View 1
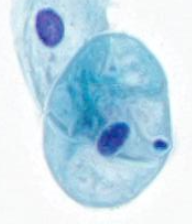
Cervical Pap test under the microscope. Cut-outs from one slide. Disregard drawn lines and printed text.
{"finding": "parabasal cell(s)", "category": "normal cellular component"}
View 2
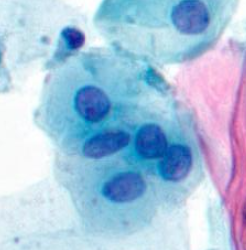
{"finding": "squamous metaplasia", "category": "non-neoplastic finding"}
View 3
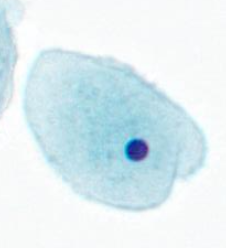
{"finding": "intermediate squamous cell(s)", "category": "normal cellular component"}
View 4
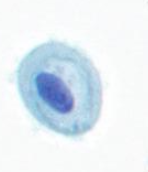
{"finding": "squamous metaplasia", "category": "non-neoplastic finding"}
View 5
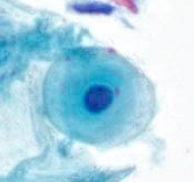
{"finding": "intermediate squamous cell(s)", "category": "normal cellular component"}